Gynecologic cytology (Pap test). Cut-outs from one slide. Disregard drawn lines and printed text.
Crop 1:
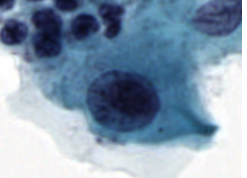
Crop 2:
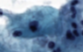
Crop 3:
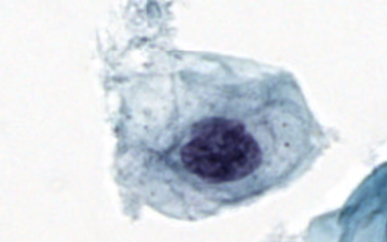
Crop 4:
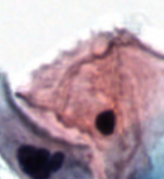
Crop 1: LSIL
Crop 2: shift in flora suggestive of bacterial vaginosis
Crop 3: LSIL
Crop 4: superficial squamous cell(s)